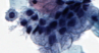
Gynecologic cytology (Pap test).
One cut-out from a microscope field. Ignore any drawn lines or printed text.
{"finding": "endocervical cell(s)", "category": "normal cellular component"}